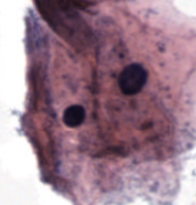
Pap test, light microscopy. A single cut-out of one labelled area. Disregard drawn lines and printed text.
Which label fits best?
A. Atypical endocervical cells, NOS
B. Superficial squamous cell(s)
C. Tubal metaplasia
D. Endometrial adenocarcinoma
B. Superficial squamous cell(s)